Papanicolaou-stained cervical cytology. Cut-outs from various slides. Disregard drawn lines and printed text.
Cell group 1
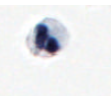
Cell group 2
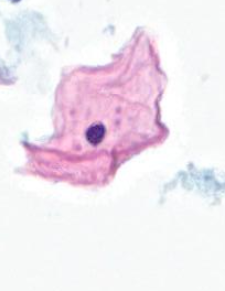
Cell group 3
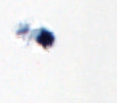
Cell group 1: neutrophil(s)
Cell group 2: superficial squamous cell(s)
Cell group 3: neutrophil(s)